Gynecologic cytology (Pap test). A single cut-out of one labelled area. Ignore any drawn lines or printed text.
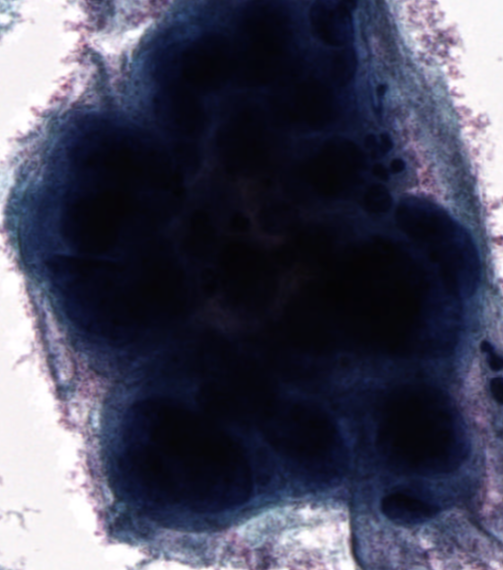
Finding: adenocarcinoma, not otherwise specified
Category: epithelial cell abnormality, glandular